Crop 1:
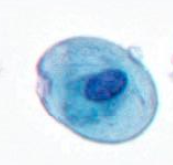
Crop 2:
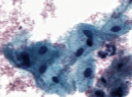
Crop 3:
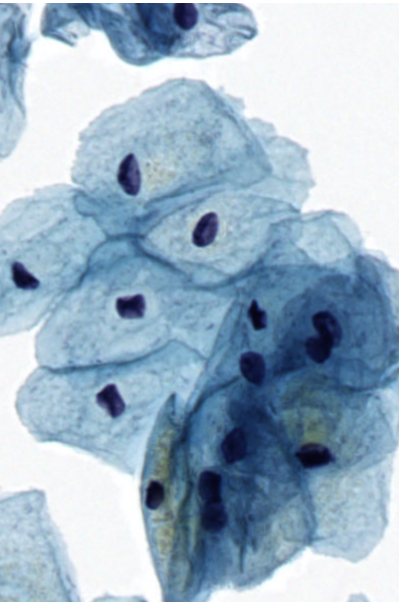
Cervical Pap test under the microscope.
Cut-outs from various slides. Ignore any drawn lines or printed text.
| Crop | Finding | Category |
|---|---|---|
| 1 | squamous metaplasia | non-neoplastic finding |
| 2 | squamous metaplasia | non-neoplastic finding |
| 3 | intermediate squamous cell(s) | normal cellular component |